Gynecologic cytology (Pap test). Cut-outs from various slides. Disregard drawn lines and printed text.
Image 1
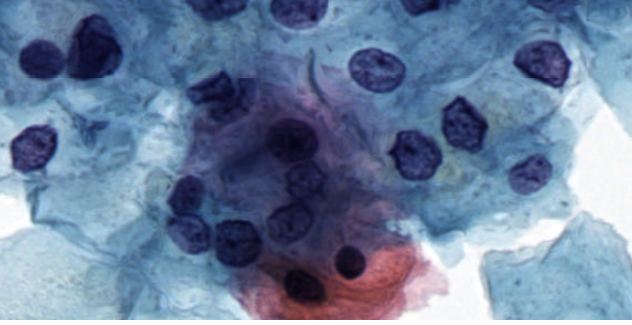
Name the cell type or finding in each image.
Low-grade squamous intraepithelial lesion (LSIL).
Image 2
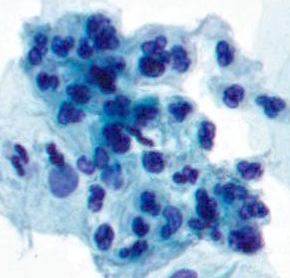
Read as neutrophil(s).
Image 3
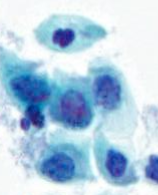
ASC-US. Category: epithelial cell abnormality, squamous.
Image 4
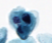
Atypical squamous cells, cannot exclude HSIL (ASC-H). Category: epithelial cell abnormality, squamous.
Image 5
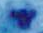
Interpretation: neutrophil(s).